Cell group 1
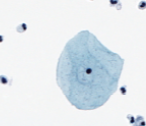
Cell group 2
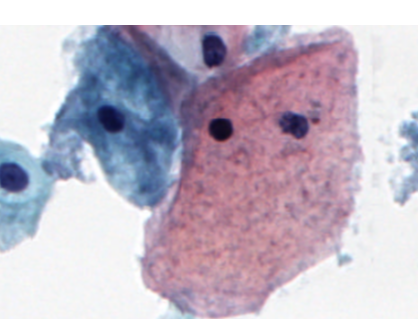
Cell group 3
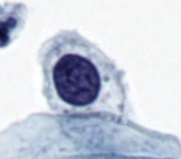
Cervical Pap test under the microscope.
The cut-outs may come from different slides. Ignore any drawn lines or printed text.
{"cell_group_1": "intermediate squamous cell(s)", "cell_group_2": "Gardnerella vaginalis", "cell_group_3": "ASC-H"}